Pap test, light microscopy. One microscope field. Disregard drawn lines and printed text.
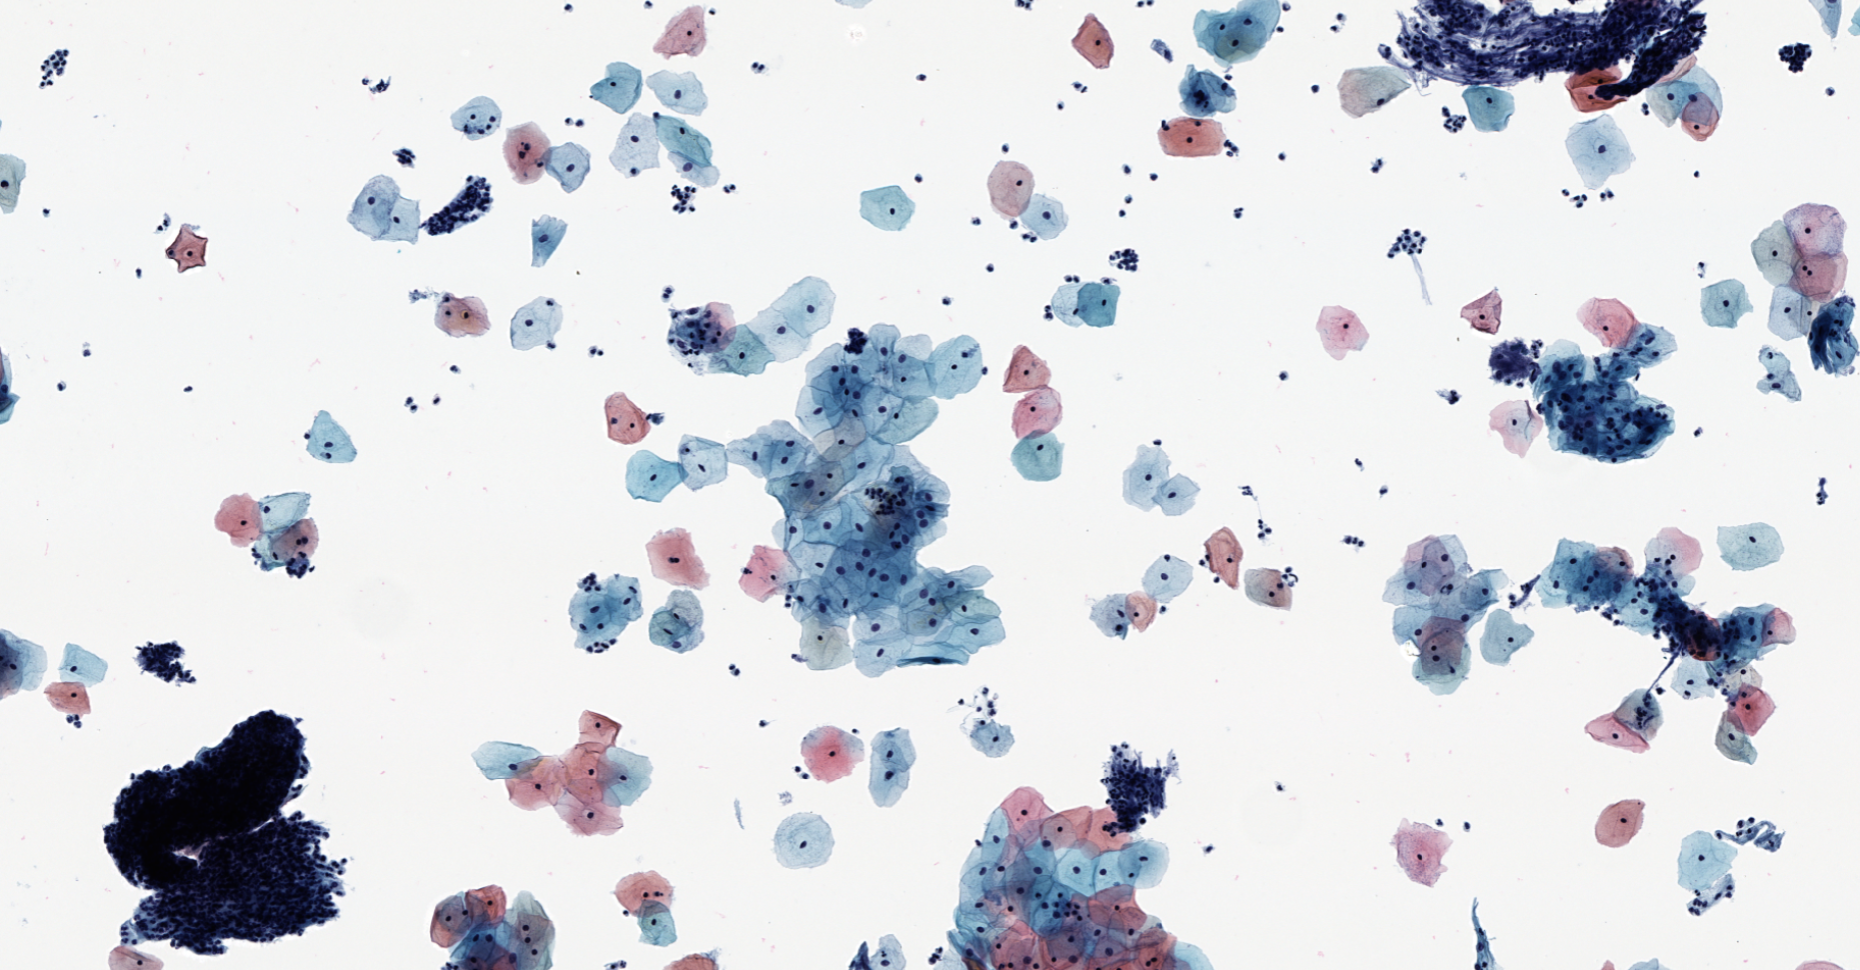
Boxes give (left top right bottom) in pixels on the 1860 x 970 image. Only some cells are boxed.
- (647 331 1066 687): intermediate squamous cell(s)